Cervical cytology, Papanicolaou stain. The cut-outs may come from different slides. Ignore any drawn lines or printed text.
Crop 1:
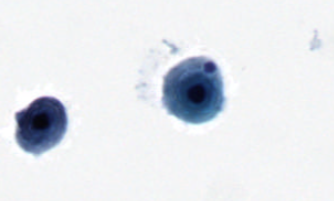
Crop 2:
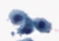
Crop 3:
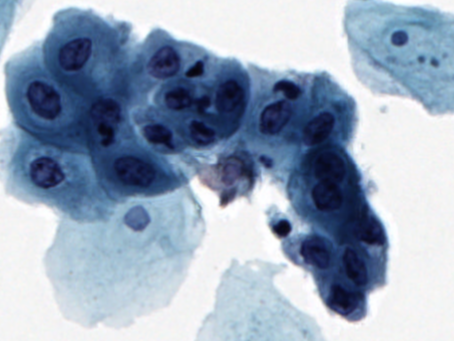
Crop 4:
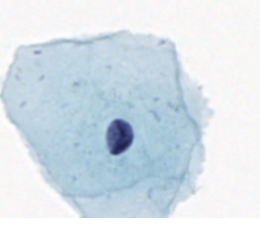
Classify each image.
Crop 1: parabasal cell(s)
Crop 2: squamous metaplasia
Crop 3: squamous metaplasia
Crop 4: intermediate squamous cell(s)